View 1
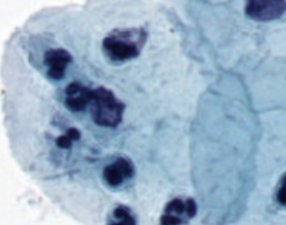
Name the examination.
Cervical cytology, Papanicolaou stain.
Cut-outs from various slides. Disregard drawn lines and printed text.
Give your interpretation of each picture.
This shows superficial squamous cell(s).
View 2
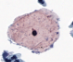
Seen here: superficial squamous cell(s) (category: normal cellular component).
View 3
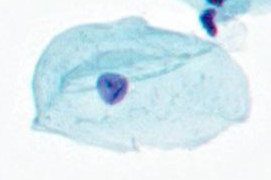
Intermediate squamous cell(s).
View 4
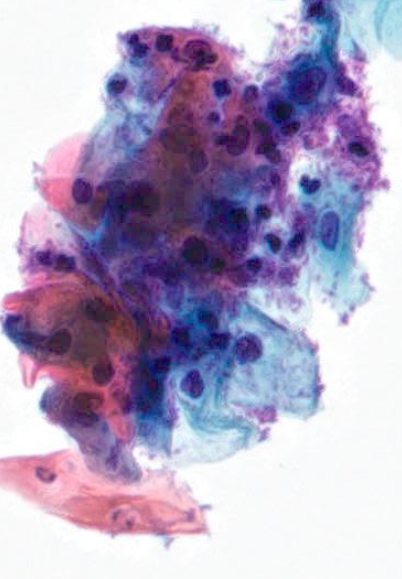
Keratotic change.
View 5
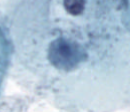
Interpretation: Trichomonas vaginalis.
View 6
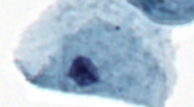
Interpretation: intermediate squamous cell(s).